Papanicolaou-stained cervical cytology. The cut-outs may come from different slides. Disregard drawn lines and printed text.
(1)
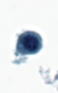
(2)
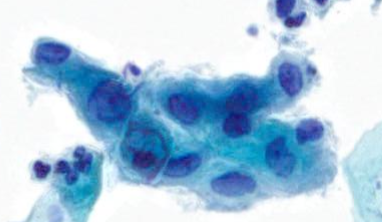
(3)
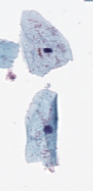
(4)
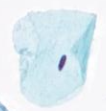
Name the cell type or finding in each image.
Image 1: squamous metaplasia
Image 2: squamous cell(s) with repair
Image 3: intermediate squamous cell(s)
Image 4: superficial squamous cell(s)